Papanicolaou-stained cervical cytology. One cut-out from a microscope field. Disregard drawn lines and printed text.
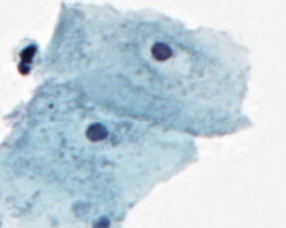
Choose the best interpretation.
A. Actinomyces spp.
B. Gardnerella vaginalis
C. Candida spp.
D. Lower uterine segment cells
B. Gardnerella vaginalis